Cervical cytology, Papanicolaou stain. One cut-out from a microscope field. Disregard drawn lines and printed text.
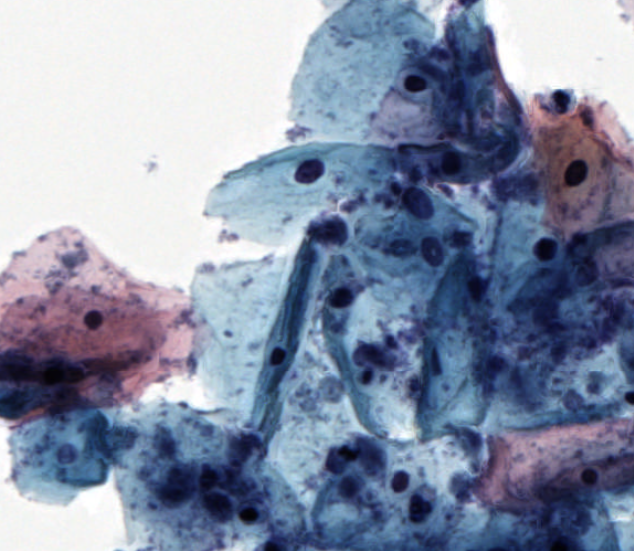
Seen here: shift in flora suggestive of bacterial vaginosis (category: organism).